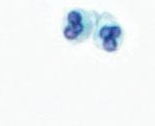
Pap test, light microscopy.
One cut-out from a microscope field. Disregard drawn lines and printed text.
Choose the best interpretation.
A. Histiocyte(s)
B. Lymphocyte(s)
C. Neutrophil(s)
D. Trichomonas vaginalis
C. Neutrophil(s)